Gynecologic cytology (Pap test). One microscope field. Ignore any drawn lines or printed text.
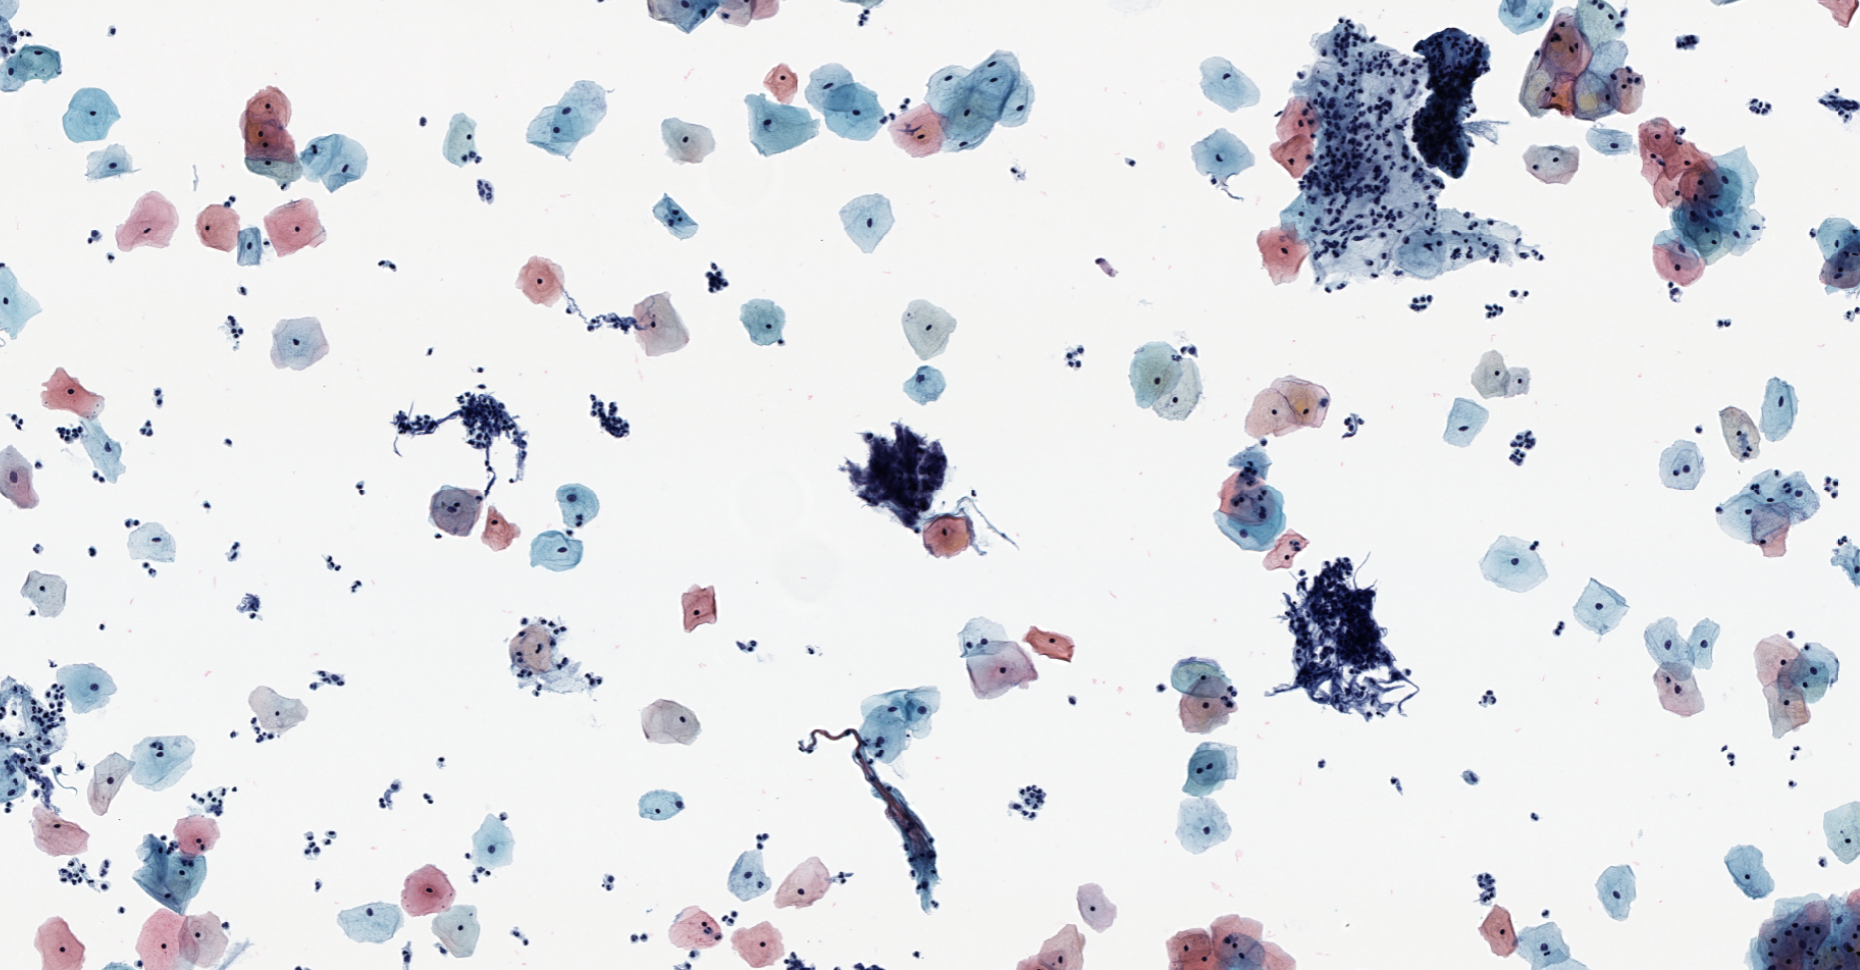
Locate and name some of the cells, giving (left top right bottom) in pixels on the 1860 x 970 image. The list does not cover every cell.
- (831 417 990 551): Actinomyces spp.